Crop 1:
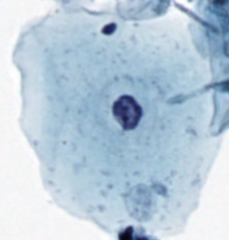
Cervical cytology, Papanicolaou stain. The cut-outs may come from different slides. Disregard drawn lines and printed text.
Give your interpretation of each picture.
Seen here: intermediate squamous cell(s) (category: normal cellular component).
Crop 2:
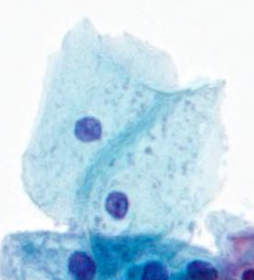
This shows intermediate squamous cell(s).
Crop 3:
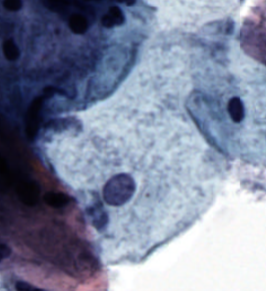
Read as Gardnerella vaginalis (shift in flora suggestive of bacterial vaginosis).
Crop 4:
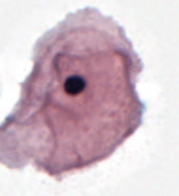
Interpretation: superficial squamous cell(s).
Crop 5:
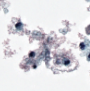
Read as Candida spp.